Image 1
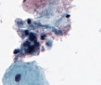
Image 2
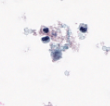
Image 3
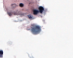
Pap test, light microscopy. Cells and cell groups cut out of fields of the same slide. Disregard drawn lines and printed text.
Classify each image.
Image 1: Trichomonas vaginalis
Image 2: Trichomonas vaginalis
Image 3: Trichomonas vaginalis